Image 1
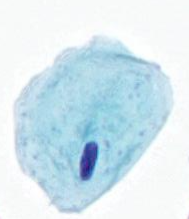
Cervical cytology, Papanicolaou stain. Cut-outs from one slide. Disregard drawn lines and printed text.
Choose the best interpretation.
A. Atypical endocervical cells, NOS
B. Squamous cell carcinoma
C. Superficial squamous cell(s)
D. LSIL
C. Superficial squamous cell(s)
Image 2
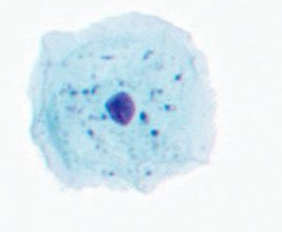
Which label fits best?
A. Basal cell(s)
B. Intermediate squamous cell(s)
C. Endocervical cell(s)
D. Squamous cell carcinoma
B. Intermediate squamous cell(s)
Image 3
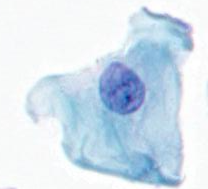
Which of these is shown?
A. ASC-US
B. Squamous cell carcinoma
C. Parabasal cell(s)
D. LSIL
A. ASC-US